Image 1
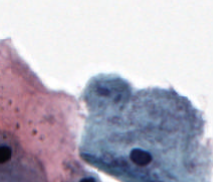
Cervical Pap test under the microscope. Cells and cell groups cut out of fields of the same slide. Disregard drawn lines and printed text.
Interpretation: Trichomonas vaginalis.
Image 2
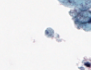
This shows Trichomonas vaginalis.
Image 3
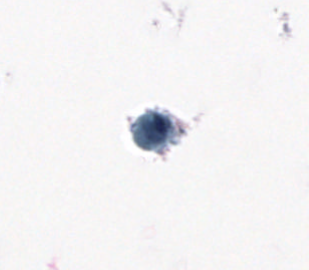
Trichomonas vaginalis.
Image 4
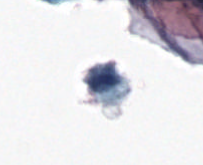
Seen here: Trichomonas vaginalis (category: organism).
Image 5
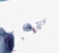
Trichomonas vaginalis. Category: organism.
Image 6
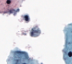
Read as Trichomonas vaginalis.